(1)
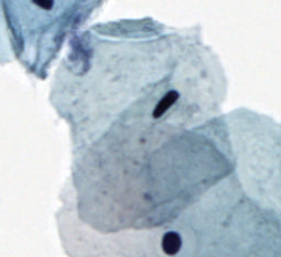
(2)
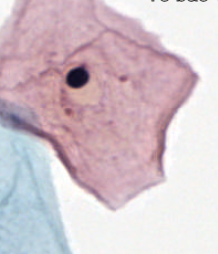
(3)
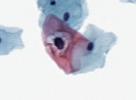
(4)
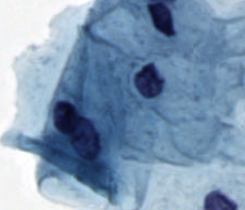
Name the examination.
Gynecologic cytology (Pap test).
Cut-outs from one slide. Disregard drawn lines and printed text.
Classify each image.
Image 1: superficial squamous cell(s)
Image 2: superficial squamous cell(s)
Image 3: low-grade squamous intraepithelial lesion (LSIL)
Image 4: intermediate squamous cell(s)